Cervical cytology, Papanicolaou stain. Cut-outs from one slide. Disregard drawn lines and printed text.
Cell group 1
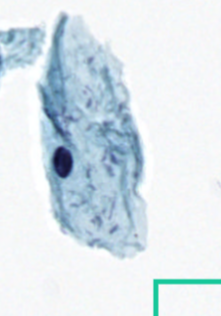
Interpretation: superficial squamous cell(s).
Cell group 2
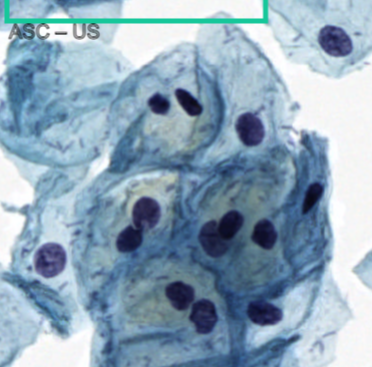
This shows atypical squamous cells of undetermined significance (ASC-US).
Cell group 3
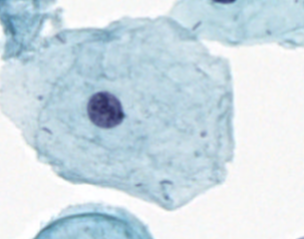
Intermediate squamous cell(s).
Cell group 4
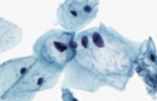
Interpretation: atypical squamous cells of undetermined significance (ASC-US).
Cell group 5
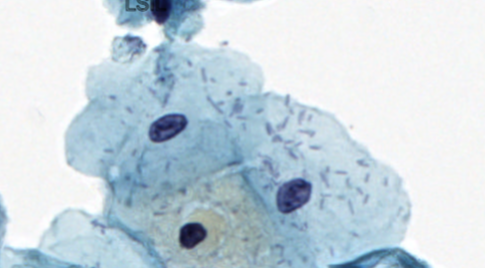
Seen here: intermediate squamous cell(s) (category: normal cellular component).
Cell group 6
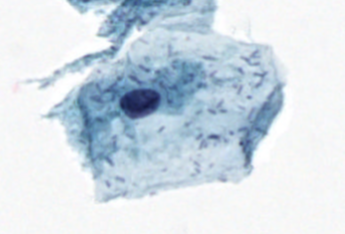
The finding here is intermediate squamous cell(s).